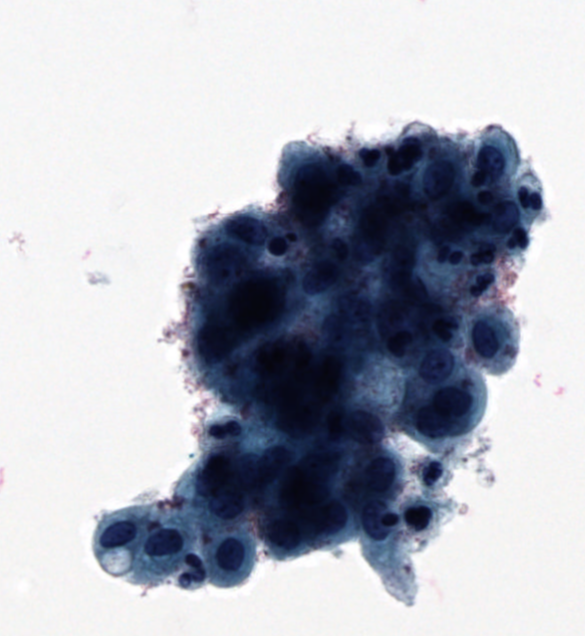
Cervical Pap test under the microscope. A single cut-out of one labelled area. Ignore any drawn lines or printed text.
{"finding": "parabasal cell(s)", "category": "normal cellular component"}